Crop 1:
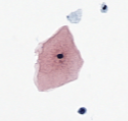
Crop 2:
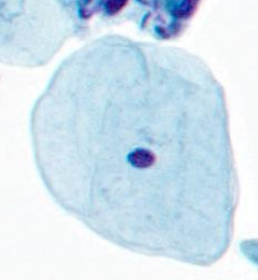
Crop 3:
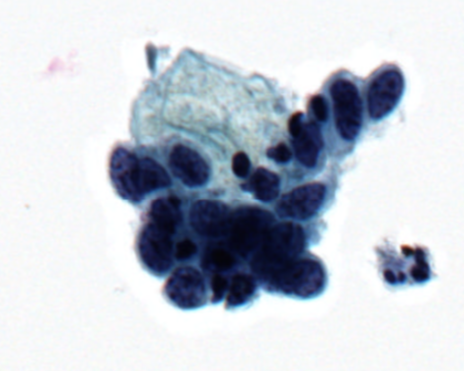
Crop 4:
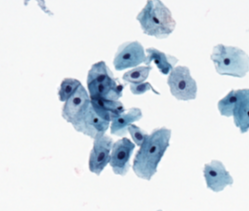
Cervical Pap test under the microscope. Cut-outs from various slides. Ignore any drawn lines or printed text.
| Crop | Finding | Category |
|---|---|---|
| 1 | superficial squamous cell(s) | normal cellular component |
| 2 | superficial squamous cell(s) | normal cellular component |
| 3 | high-grade squamous intraepithelial lesion (HSIL) | epithelial cell abnormality, squamous |
| 4 | intermediate squamous cell(s) | normal cellular component |